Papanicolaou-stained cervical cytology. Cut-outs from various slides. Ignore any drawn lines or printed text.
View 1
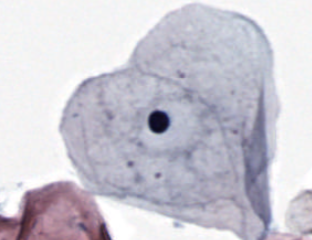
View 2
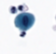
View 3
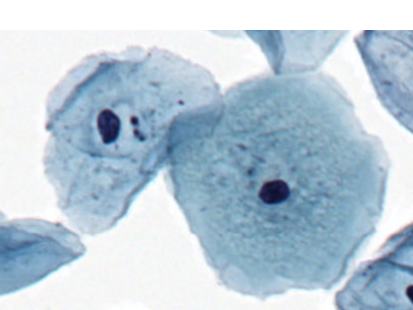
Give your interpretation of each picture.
View 1: superficial squamous cell(s)
View 2: squamous metaplasia
View 3: intermediate squamous cell(s)